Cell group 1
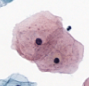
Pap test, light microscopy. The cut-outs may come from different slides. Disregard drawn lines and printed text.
Superficial squamous cell(s).
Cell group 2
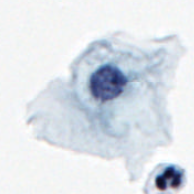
Read as intermediate squamous cell(s).
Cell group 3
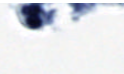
This shows neutrophil(s).
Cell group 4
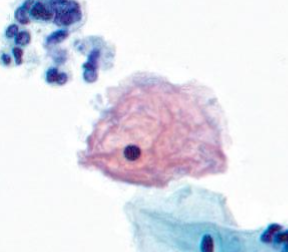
Superficial squamous cell(s).
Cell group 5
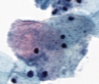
Read as Gardnerella vaginalis.
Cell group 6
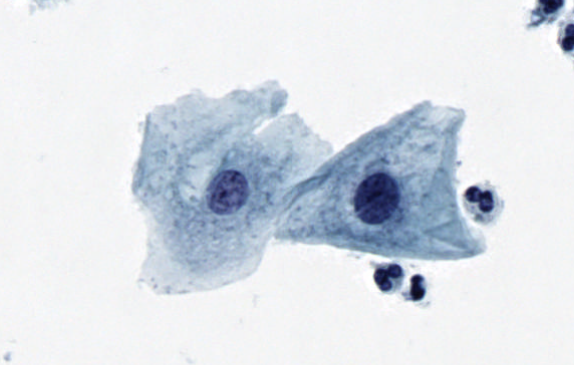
This shows intermediate squamous cell(s).